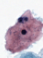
Cervical Pap test under the microscope.
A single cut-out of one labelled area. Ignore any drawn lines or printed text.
{"finding": "superficial squamous cell(s)", "category": "normal cellular component"}